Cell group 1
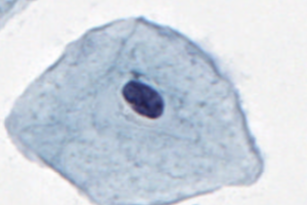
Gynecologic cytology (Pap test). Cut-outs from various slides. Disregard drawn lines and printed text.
Seen here: intermediate squamous cell(s) (category: normal cellular component).
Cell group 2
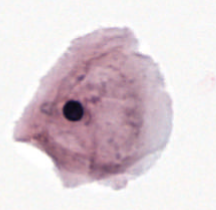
This shows superficial squamous cell(s).
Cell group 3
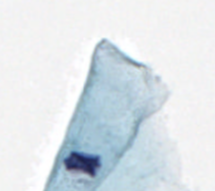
Seen here: superficial squamous cell(s) (category: normal cellular component).
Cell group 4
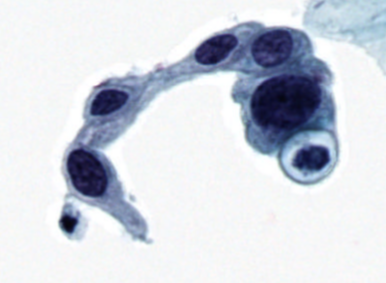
ASC-H.
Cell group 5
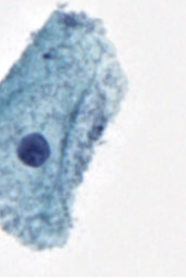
Seen here: intermediate squamous cell(s) (category: normal cellular component).